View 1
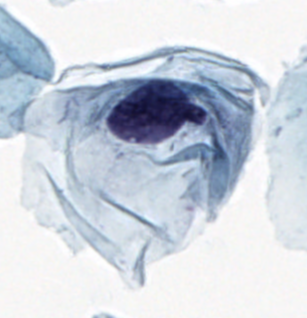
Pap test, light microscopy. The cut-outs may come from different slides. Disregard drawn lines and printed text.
{"finding": "LSIL", "category": "epithelial cell abnormality, squamous"}
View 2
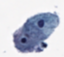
{"finding": "Gardnerella vaginalis", "category": "organism"}
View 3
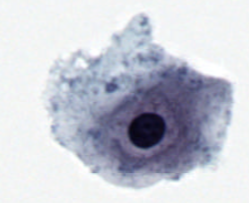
{"finding": "Gardnerella vaginalis", "category": "organism"}
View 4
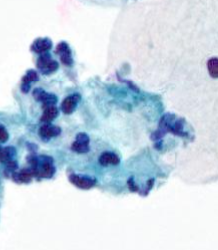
{"finding": "neutrophil(s)"}
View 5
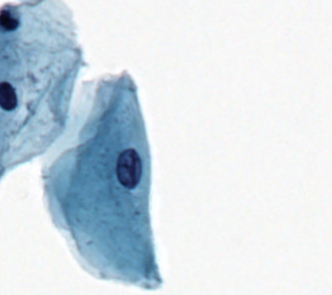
{"finding": "intermediate squamous cell(s)", "category": "normal cellular component"}